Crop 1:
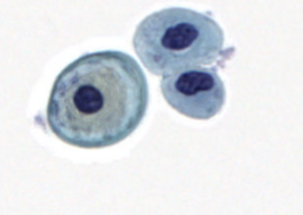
Cervical Pap test under the microscope.
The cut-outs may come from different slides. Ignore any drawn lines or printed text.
Finding: atypical squamous cells, cannot exclude HSIL (ASC-H)
Category: epithelial cell abnormality, squamous
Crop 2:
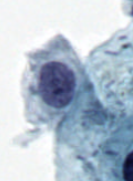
Finding: atypical squamous cells of undetermined significance (ASC-US)
Category: epithelial cell abnormality, squamous
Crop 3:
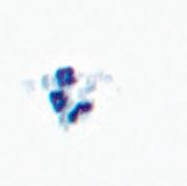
Finding: neutrophil(s)
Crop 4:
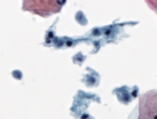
Finding: Trichomonas vaginalis
Category: organism
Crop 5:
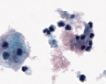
Finding: Trichomonas vaginalis
Category: organism
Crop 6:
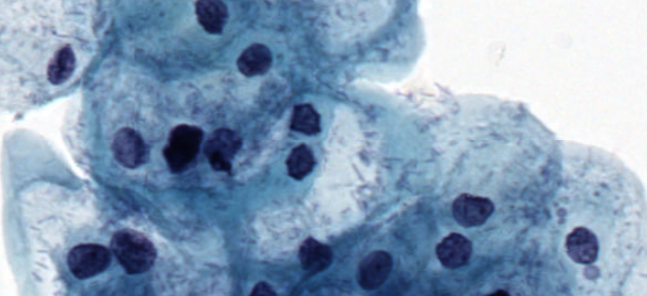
Finding: intermediate squamous cell(s)
Category: normal cellular component
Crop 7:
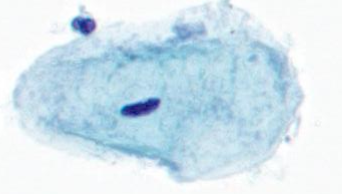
Finding: superficial squamous cell(s)
Category: normal cellular component
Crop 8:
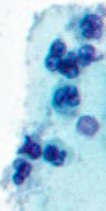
Finding: neutrophil(s)